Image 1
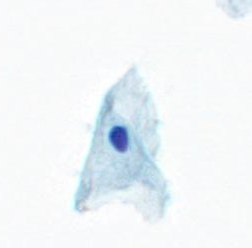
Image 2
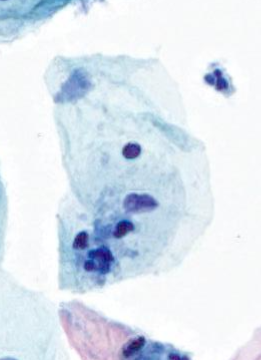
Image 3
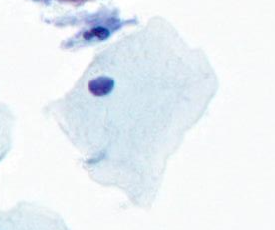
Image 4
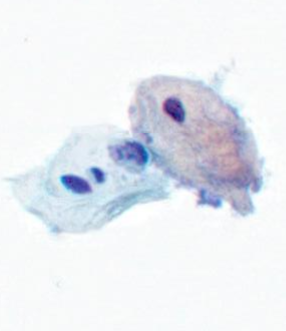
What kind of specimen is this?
Papanicolaou-stained cervical cytology.
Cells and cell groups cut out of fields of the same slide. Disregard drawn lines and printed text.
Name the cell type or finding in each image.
Image 1: intermediate squamous cell(s)
Image 2: superficial squamous cell(s)
Image 3: superficial squamous cell(s)
Image 4: superficial squamous cell(s)